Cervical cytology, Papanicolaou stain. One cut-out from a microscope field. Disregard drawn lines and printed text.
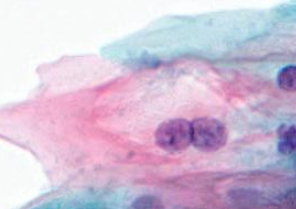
Finding: low-grade squamous intraepithelial lesion (LSIL)
Category: epithelial cell abnormality, squamous